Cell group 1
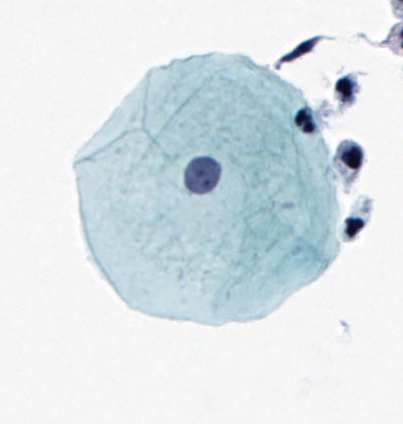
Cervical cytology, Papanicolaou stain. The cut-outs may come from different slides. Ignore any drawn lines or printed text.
{"finding": "intermediate squamous cell(s)", "category": "normal cellular component"}
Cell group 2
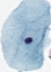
{"finding": "superficial squamous cell(s)", "category": "normal cellular component"}
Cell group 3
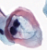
{"finding": "LSIL", "category": "epithelial cell abnormality, squamous"}
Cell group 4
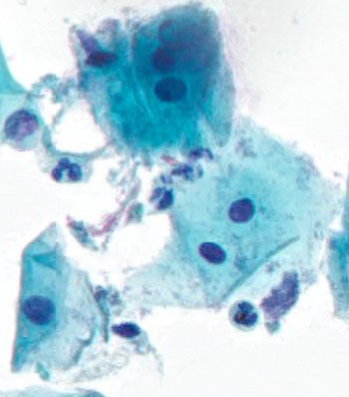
{"finding": "intermediate squamous cell(s)", "category": "normal cellular component"}
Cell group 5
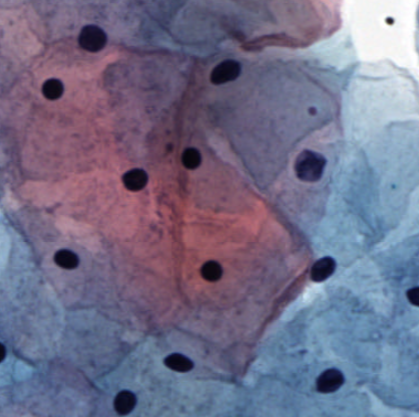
{"finding": "superficial squamous cell(s)", "category": "normal cellular component"}
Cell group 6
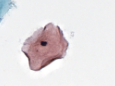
{"finding": "superficial squamous cell(s)", "category": "normal cellular component"}
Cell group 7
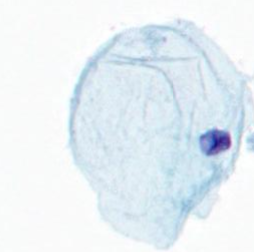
{"finding": "intermediate squamous cell(s)", "category": "normal cellular component"}
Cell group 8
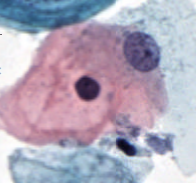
{"finding": "superficial squamous cell(s)", "category": "normal cellular component"}